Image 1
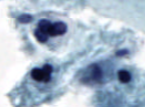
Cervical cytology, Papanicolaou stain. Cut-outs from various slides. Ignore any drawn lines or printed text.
Interpretation: neutrophil(s).
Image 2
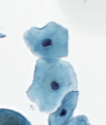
The finding here is intermediate squamous cell(s).
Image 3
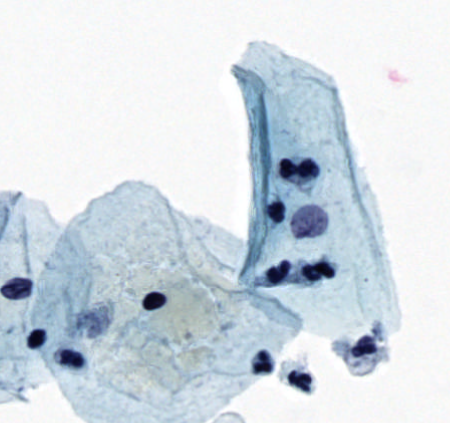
Superficial squamous cell(s).
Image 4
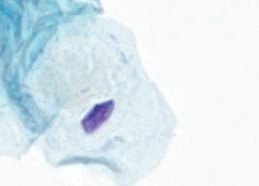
This shows intermediate squamous cell(s).
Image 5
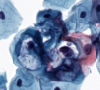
Read as low-grade squamous intraepithelial lesion (LSIL).